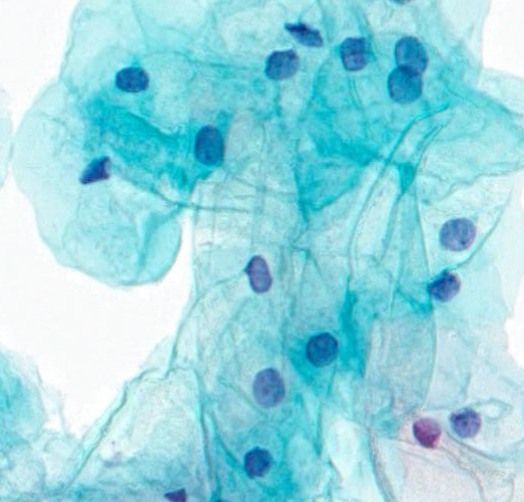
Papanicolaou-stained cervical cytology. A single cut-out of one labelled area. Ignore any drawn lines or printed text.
Seen here: intermediate squamous cell(s) (category: normal cellular component).